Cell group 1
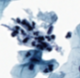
Pap test, light microscopy.
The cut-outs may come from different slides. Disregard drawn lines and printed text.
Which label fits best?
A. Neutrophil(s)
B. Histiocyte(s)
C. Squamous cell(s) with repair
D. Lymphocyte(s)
A. Neutrophil(s)
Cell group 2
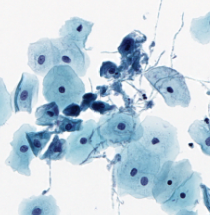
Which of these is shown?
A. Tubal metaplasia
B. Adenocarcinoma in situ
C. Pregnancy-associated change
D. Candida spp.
D. Candida spp.